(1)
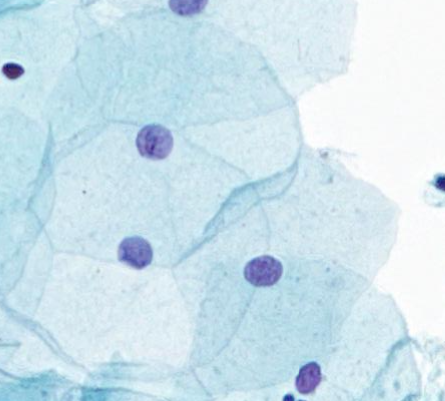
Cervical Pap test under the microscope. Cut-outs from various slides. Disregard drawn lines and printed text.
Finding: intermediate squamous cell(s)
Category: normal cellular component
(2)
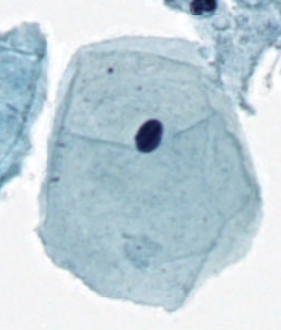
Finding: intermediate squamous cell(s)
Category: normal cellular component
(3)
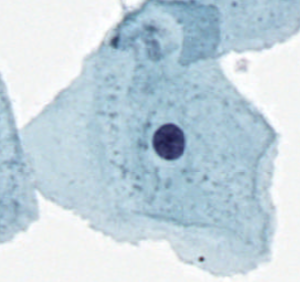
Finding: intermediate squamous cell(s)
Category: normal cellular component
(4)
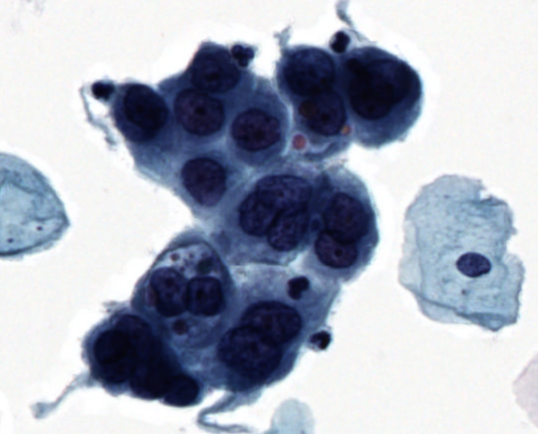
Finding: adenocarcinoma in situ (AIS)
Category: epithelial cell abnormality, glandular
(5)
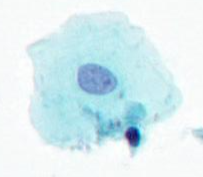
Finding: intermediate squamous cell(s)
Category: normal cellular component